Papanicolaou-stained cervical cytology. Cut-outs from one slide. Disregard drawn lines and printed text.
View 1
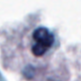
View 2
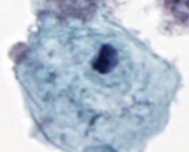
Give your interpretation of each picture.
View 1: neutrophil(s)
View 2: superficial squamous cell(s)